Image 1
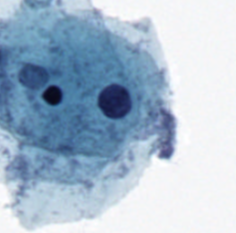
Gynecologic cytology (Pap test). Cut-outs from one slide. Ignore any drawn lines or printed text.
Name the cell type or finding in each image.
Intermediate squamous cell(s).
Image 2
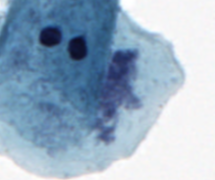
Superficial squamous cell(s). Category: normal cellular component.
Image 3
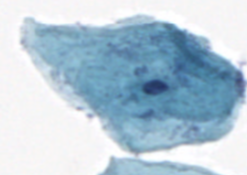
Read as superficial squamous cell(s).
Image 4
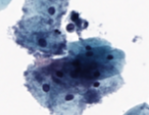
The finding here is shift in flora suggestive of bacterial vaginosis.
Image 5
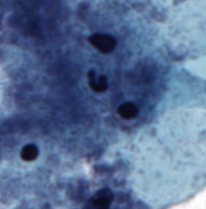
Seen here: shift in flora suggestive of bacterial vaginosis (category: organism).
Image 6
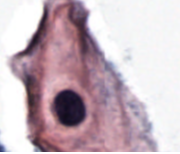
Seen here: superficial squamous cell(s) (category: normal cellular component).